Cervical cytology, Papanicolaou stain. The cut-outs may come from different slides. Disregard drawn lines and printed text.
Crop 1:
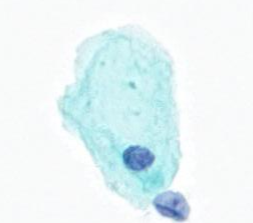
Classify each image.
Seen here: intermediate squamous cell(s) (category: normal cellular component).
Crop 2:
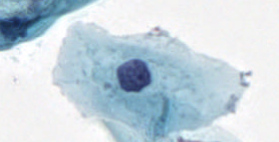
Intermediate squamous cell(s). Category: normal cellular component.
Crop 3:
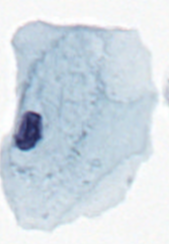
Superficial squamous cell(s).
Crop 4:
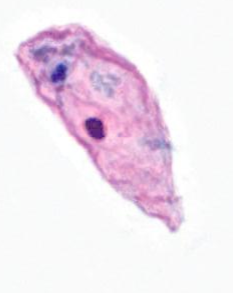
Read as superficial squamous cell(s).